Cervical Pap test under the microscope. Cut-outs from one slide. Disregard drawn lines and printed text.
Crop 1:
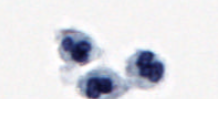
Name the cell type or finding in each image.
Read as polymorphonuclear neutrophil(s).
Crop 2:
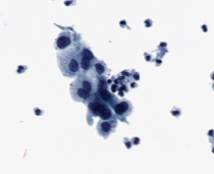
The finding here is ASC-H.
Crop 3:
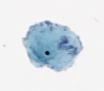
The finding here is shift in flora suggestive of bacterial vaginosis.
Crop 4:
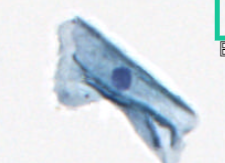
The finding here is intermediate squamous cell(s).